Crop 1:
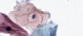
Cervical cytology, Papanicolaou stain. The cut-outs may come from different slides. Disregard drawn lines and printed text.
{"finding": "keratotic change", "category": "non-neoplastic finding"}
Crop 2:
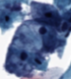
{"finding": "Gardnerella vaginalis", "category": "organism"}
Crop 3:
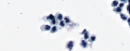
{"finding": "neutrophil(s)"}
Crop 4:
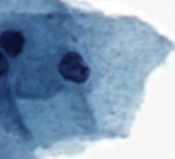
{"finding": "intermediate squamous cell(s)", "category": "normal cellular component"}
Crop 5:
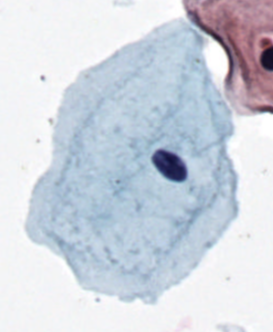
{"finding": "intermediate squamous cell(s)", "category": "normal cellular component"}
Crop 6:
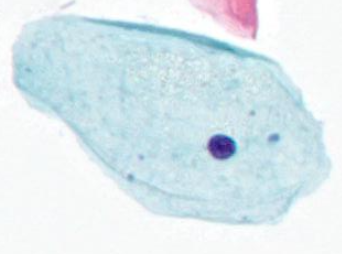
{"finding": "superficial squamous cell(s)", "category": "normal cellular component"}
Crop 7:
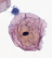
{"finding": "superficial squamous cell(s)", "category": "normal cellular component"}
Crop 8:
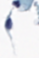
{"finding": "endocervical cell(s)", "category": "normal cellular component"}